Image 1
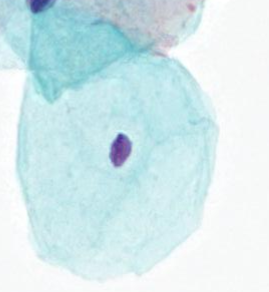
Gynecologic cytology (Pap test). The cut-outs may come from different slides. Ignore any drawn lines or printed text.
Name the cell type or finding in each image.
The finding here is superficial squamous cell(s).
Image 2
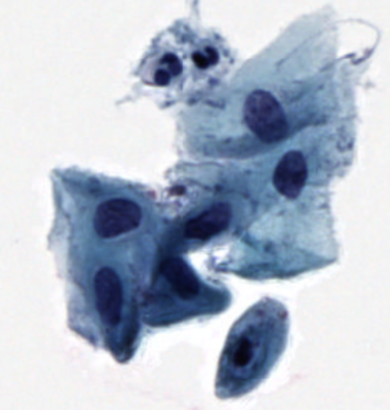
The finding here is squamous cell(s) with repair.
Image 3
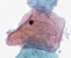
Superficial squamous cell(s).
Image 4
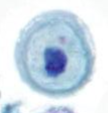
This shows squamous cell(s) with a perinuclear halo.
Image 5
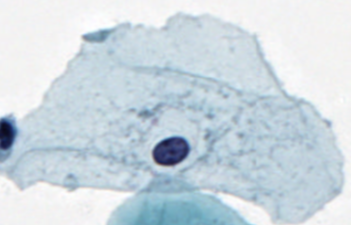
Superficial squamous cell(s).
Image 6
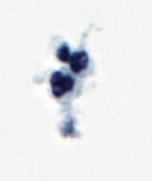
Interpretation: neutrophil(s).
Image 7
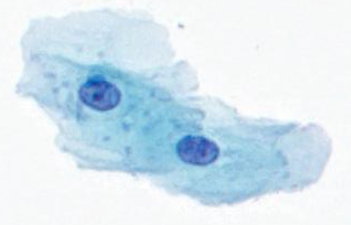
Read as intermediate squamous cell(s).
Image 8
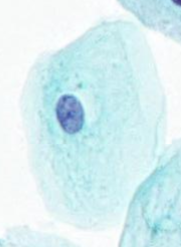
Intermediate squamous cell(s). Category: normal cellular component.